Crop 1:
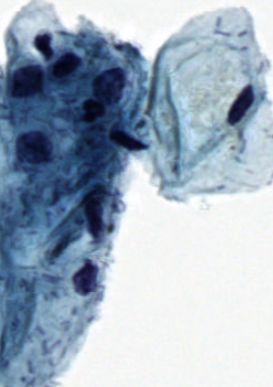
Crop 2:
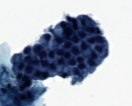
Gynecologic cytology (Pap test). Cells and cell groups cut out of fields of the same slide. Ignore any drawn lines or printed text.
Crop 1: ASC-US
Crop 2: endocervical glandular cell(s)